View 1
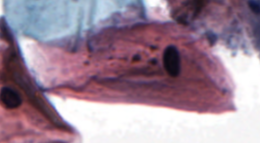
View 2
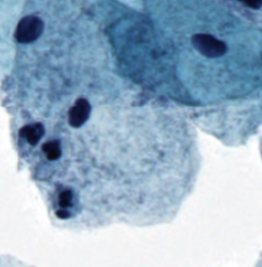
Cervical Pap test under the microscope.
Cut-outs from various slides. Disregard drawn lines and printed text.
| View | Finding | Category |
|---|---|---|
| 1 | superficial squamous cell(s) | normal cellular component |
| 2 | superficial squamous cell(s) | normal cellular component |